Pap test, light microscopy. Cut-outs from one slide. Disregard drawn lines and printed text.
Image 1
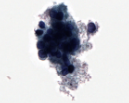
Interpretation: HSIL.
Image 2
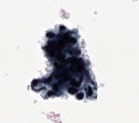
HSIL. Category: epithelial cell abnormality, squamous.
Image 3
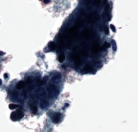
Read as HSIL.
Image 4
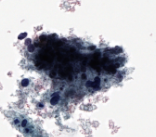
HSIL.
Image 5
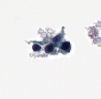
HSIL. Category: epithelial cell abnormality, squamous.